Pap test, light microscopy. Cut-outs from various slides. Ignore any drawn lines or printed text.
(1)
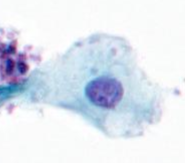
Finding: intermediate squamous cell(s)
Category: normal cellular component
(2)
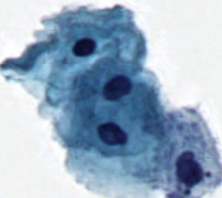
Finding: intermediate squamous cell(s)
Category: normal cellular component
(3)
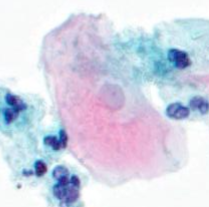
Finding: intermediate squamous cell(s)
Category: normal cellular component